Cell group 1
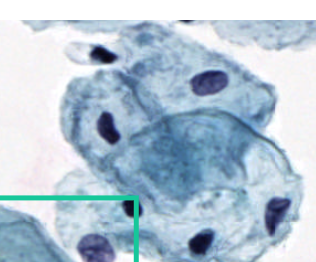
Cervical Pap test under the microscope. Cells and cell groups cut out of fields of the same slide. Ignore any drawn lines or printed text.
{"finding": "intermediate squamous cell(s)", "category": "normal cellular component"}
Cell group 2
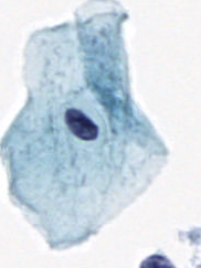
{"finding": "intermediate squamous cell(s)", "category": "normal cellular component"}
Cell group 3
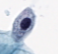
{"finding": "ASC-US", "category": "epithelial cell abnormality, squamous"}
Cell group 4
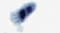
{"finding": "ASC-H", "category": "epithelial cell abnormality, squamous"}